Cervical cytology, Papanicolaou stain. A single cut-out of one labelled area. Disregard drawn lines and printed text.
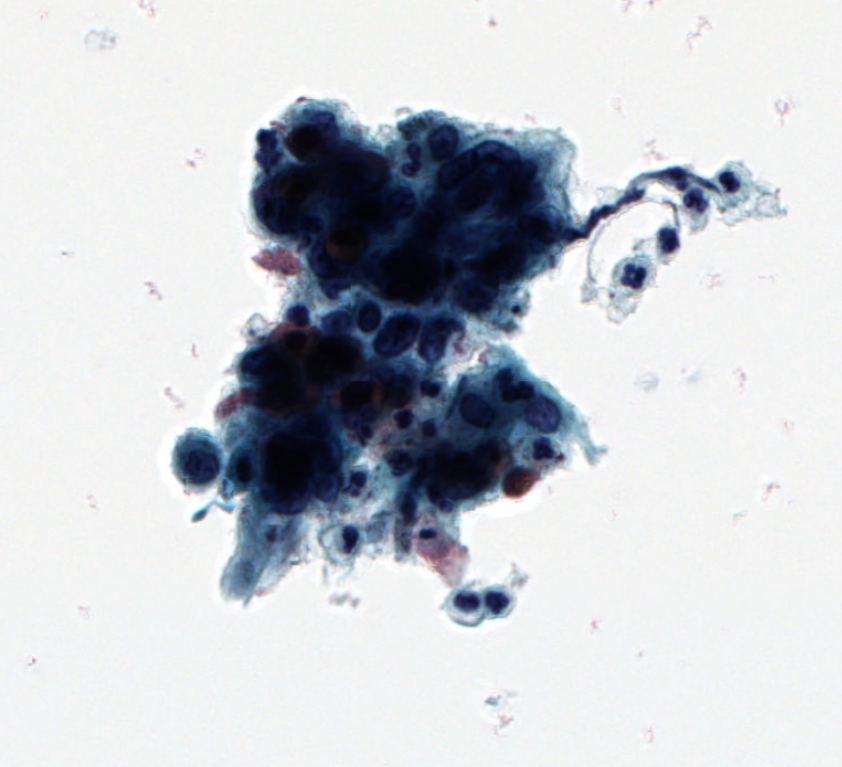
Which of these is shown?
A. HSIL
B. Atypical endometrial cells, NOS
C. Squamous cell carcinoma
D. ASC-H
C. Squamous cell carcinoma